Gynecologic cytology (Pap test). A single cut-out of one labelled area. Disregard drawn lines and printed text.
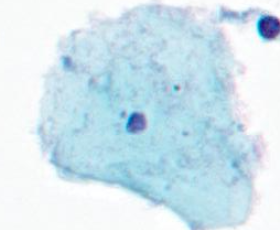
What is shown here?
The finding here is superficial squamous cell(s).